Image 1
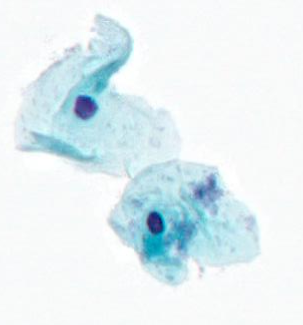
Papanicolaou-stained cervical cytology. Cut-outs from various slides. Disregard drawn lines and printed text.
Seen here: intermediate squamous cell(s) (category: normal cellular component).
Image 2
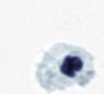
The finding here is polymorphonuclear neutrophil(s).